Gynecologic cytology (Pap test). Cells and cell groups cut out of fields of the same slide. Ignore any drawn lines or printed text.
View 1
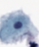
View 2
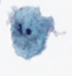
View 1: intermediate squamous cell(s)
View 2: intermediate squamous cell(s)